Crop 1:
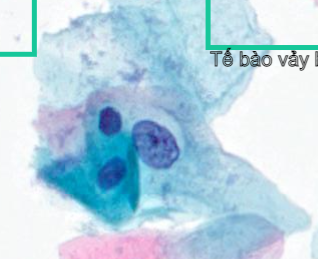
Cervical cytology, Papanicolaou stain.
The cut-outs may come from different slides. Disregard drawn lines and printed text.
Seen here: atypical squamous cells of undetermined significance (ASC-US) (category: epithelial cell abnormality, squamous).
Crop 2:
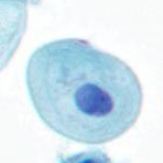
Seen here: parabasal cell(s) (category: normal cellular component).
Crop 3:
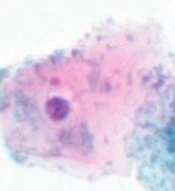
Seen here: shift in flora suggestive of bacterial vaginosis (category: organism).
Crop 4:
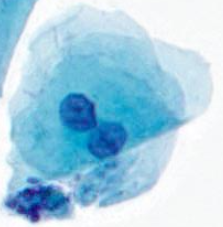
Intermediate squamous cell(s). Category: normal cellular component.